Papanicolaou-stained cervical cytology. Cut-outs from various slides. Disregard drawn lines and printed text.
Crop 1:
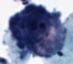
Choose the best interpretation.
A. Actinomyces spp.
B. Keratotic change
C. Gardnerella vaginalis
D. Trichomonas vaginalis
C. Gardnerella vaginalis
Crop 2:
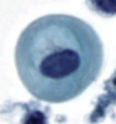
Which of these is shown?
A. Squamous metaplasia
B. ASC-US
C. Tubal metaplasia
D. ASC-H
A. Squamous metaplasia
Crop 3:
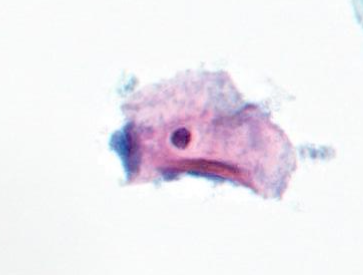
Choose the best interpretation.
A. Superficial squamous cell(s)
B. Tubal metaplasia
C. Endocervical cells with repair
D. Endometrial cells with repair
A. Superficial squamous cell(s)